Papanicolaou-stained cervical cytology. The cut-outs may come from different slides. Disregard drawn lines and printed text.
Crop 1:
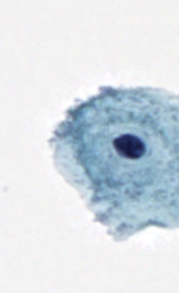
Finding: intermediate squamous cell(s)
Category: normal cellular component
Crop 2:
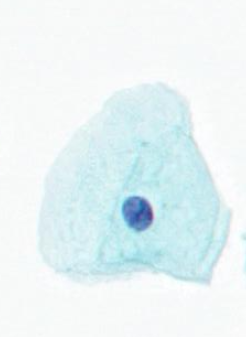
Finding: superficial squamous cell(s)
Category: normal cellular component